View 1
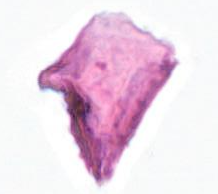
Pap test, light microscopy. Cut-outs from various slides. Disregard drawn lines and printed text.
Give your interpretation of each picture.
Superficial squamous cell(s).
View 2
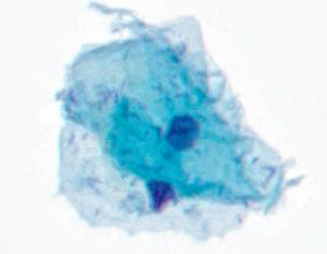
This shows intermediate squamous cell(s).
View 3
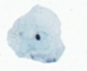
Interpretation: superficial squamous cell(s).
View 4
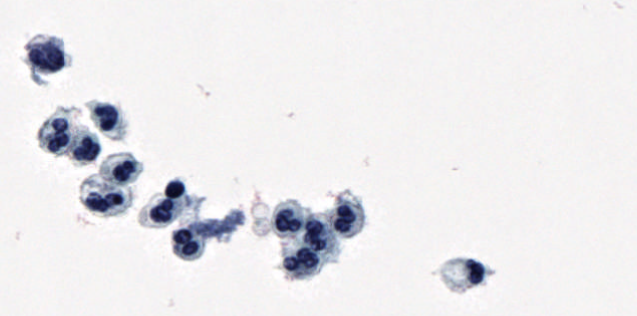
Read as polymorphonuclear neutrophil(s).
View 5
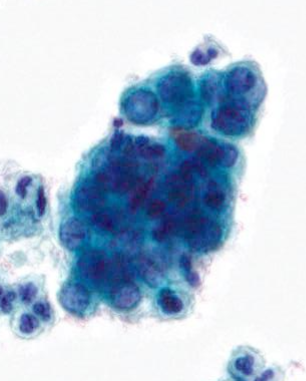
Read as squamous cell carcinoma (SCC).